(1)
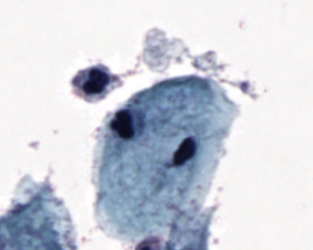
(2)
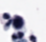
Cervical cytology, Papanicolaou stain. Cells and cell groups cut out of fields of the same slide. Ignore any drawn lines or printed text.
Image 1: superficial squamous cell(s)
Image 2: cellular changes consistent with herpes simplex virus